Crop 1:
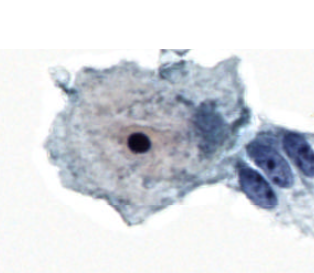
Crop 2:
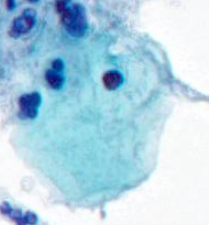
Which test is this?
Papanicolaou-stained cervical cytology.
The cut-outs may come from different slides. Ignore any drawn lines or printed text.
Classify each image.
Crop 1: superficial squamous cell(s)
Crop 2: superficial squamous cell(s)